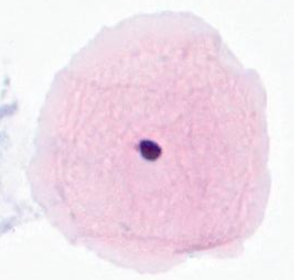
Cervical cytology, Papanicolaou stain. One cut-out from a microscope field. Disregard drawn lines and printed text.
Finding: superficial squamous cell(s)
Category: normal cellular component